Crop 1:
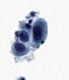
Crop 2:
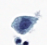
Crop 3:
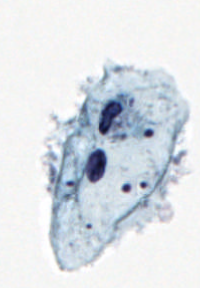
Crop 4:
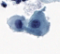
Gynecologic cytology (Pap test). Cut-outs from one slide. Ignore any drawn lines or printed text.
{"crop_1": "HSIL", "crop_2": "parabasal cell(s)", "crop_3": "superficial squamous cell(s)", "crop_4": "squamous metaplasia"}